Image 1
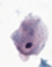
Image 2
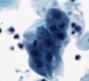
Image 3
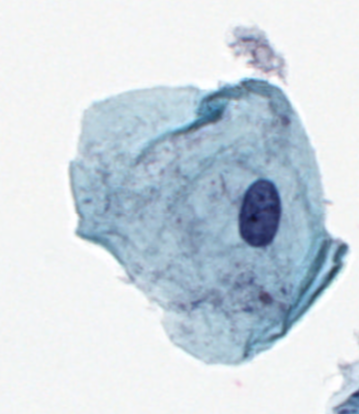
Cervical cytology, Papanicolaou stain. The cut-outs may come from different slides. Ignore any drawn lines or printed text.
{"image_1": "superficial squamous cell(s)", "image_2": "squamous metaplasia", "image_3": "intermediate squamous cell(s)"}